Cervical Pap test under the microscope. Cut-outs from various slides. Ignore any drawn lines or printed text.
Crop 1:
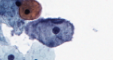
This shows Gardnerella vaginalis.
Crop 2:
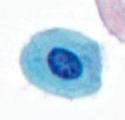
Interpretation: parabasal cell(s).
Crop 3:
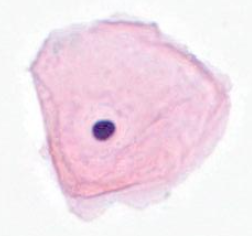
Seen here: superficial squamous cell(s) (category: normal cellular component).
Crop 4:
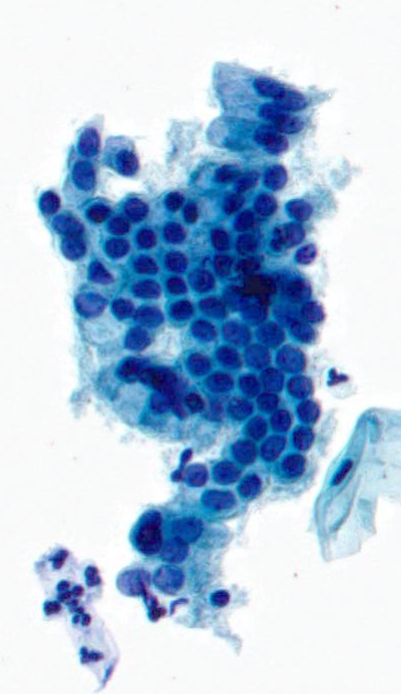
Read as endocervical cell(s).
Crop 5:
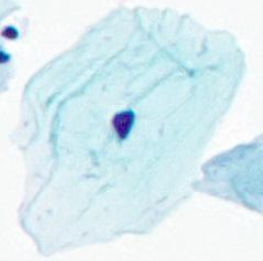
Superficial squamous cell(s).
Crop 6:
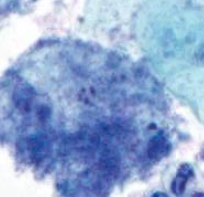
Gardnerella vaginalis.
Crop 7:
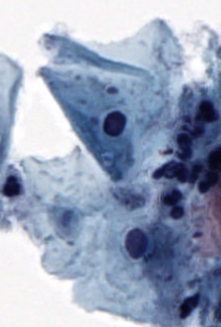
Interpretation: intermediate squamous cell(s).
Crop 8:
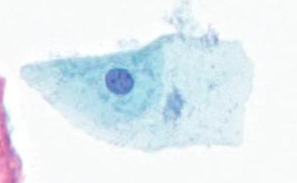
Seen here: intermediate squamous cell(s) (category: normal cellular component).